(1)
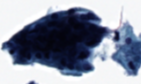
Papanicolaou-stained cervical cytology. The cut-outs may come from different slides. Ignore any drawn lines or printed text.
The finding here is fungal organisms morphologically consistent with Candida spp.
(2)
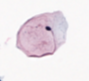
Superficial squamous cell(s). Category: normal cellular component.
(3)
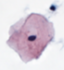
Superficial squamous cell(s).
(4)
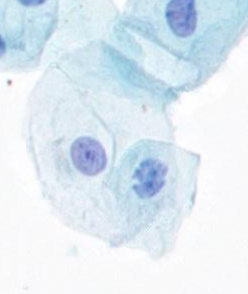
This shows intermediate squamous cell(s).
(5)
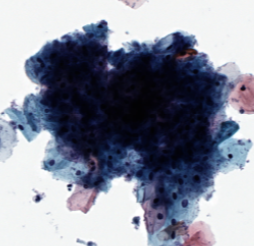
This shows Gardnerella vaginalis (shift in flora suggestive of bacterial vaginosis).
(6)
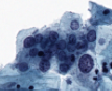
ASC-H.